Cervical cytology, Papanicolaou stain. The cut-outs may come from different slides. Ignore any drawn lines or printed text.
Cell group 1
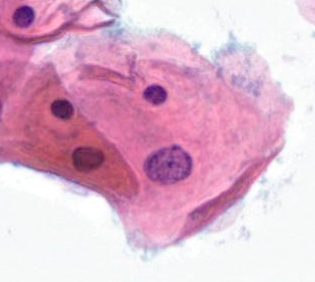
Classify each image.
Seen here: superficial squamous cell(s) (category: normal cellular component).
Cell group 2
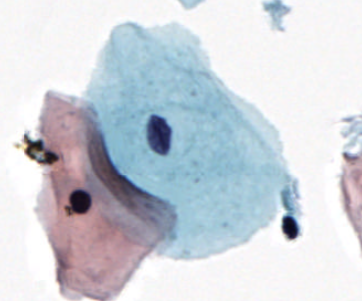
Interpretation: intermediate squamous cell(s).
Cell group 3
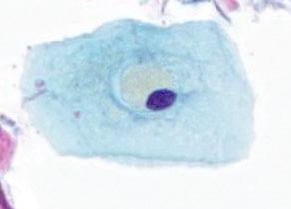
Seen here: superficial squamous cell(s) (category: normal cellular component).
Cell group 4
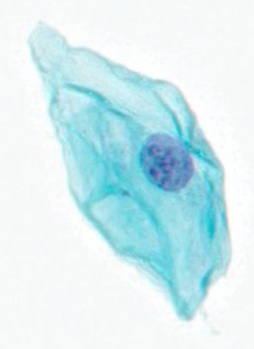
This shows atypical squamous cells of undetermined significance (ASC-US).
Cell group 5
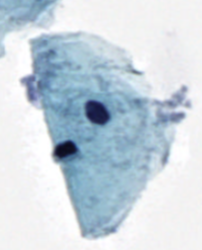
The finding here is superficial squamous cell(s).
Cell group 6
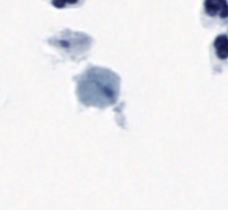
The finding here is Trichomonas vaginalis.
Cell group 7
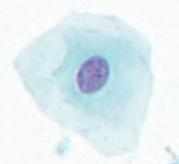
This shows intermediate squamous cell(s).
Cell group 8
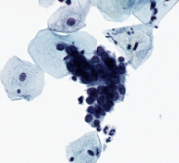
Seen here: HSIL (category: epithelial cell abnormality, squamous).